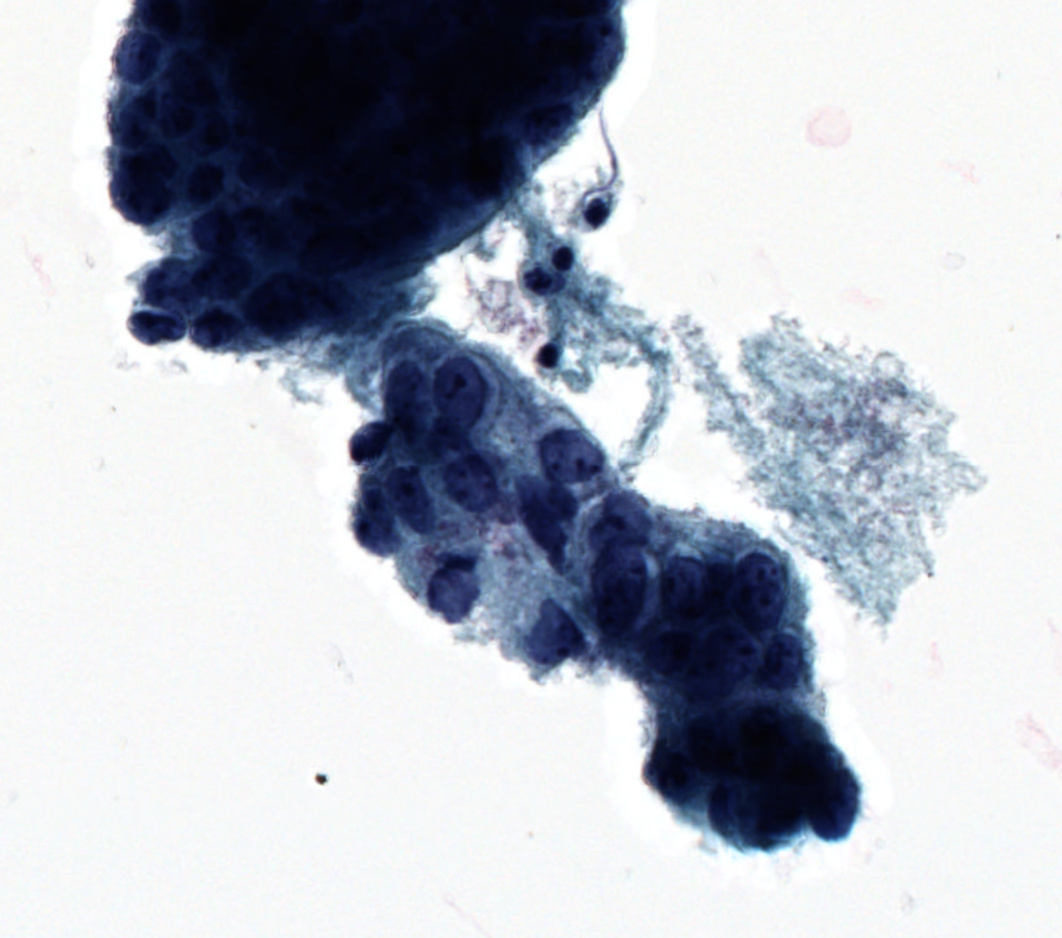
Pap test, light microscopy.
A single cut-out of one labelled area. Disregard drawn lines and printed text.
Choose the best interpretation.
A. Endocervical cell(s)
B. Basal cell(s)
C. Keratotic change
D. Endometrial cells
D. Endometrial cells